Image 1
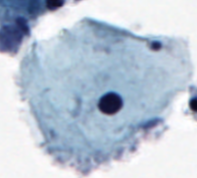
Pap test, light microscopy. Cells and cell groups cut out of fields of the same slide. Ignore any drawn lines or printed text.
Finding: superficial squamous cell(s)
Category: normal cellular component
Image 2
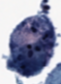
Finding: shift in flora suggestive of bacterial vaginosis
Category: organism
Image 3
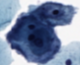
Finding: shift in flora suggestive of bacterial vaginosis
Category: organism